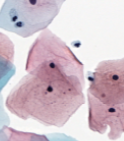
Papanicolaou-stained cervical cytology.
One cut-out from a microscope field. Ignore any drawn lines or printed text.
Finding: superficial squamous cell(s)
Category: normal cellular component